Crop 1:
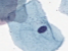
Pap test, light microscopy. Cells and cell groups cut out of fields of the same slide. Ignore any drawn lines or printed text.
This shows intermediate squamous cell(s).
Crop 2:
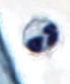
Neutrophil(s).
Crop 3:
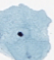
Superficial squamous cell(s).